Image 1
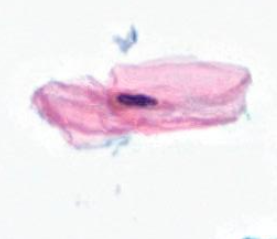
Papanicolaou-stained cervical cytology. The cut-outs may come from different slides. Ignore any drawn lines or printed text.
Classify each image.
Interpretation: superficial squamous cell(s).
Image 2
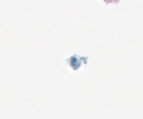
Seen here: Trichomonas vaginalis (category: organism).
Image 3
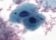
This shows squamous metaplasia.
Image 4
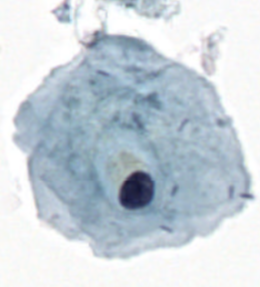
Intermediate squamous cell(s). Category: normal cellular component.
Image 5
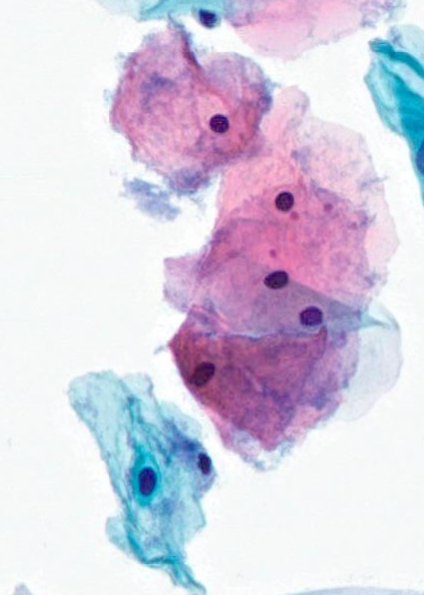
Seen here: superficial squamous cell(s) (category: normal cellular component).
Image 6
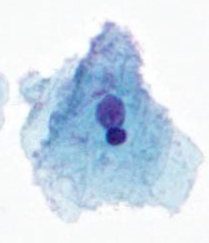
The finding here is superficial squamous cell(s).